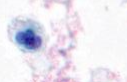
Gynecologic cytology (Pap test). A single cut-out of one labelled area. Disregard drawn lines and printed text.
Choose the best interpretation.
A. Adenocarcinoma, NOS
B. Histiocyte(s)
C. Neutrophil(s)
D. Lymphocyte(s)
C. Neutrophil(s)